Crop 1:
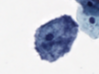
Cervical Pap test under the microscope.
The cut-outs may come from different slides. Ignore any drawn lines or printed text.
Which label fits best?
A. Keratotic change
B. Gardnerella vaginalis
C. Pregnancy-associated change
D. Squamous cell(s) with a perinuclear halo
B. Gardnerella vaginalis
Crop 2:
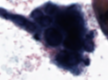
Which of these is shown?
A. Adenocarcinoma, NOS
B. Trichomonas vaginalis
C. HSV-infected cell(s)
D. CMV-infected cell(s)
C. HSV-infected cell(s)
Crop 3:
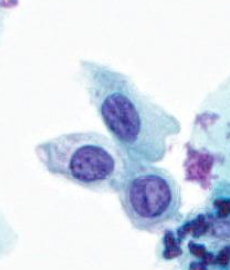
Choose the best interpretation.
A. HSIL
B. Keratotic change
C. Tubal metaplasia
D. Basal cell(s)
A. HSIL